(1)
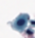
Gynecologic cytology (Pap test).
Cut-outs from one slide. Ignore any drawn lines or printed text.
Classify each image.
Seen here: basal cell(s) (category: normal cellular component).
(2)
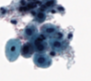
Read as parabasal cell(s).
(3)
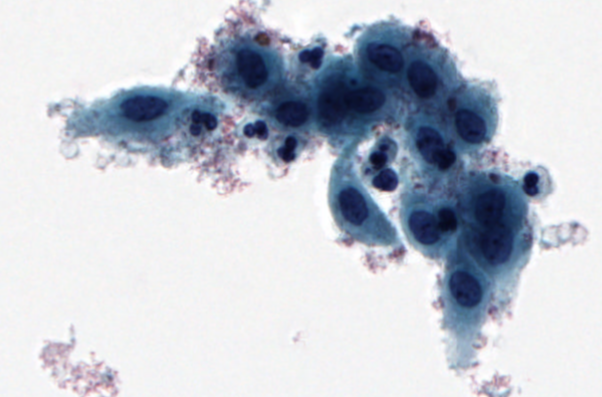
Squamous metaplasia.
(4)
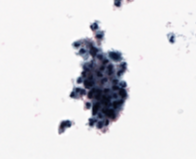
The finding here is neutrophil(s).
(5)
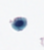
The finding here is basal cell(s).
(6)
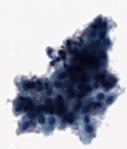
Seen here: parabasal cell(s) (category: normal cellular component).
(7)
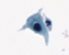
Seen here: squamous metaplasia (category: non-neoplastic finding).
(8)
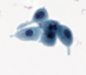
Interpretation: squamous metaplasia.